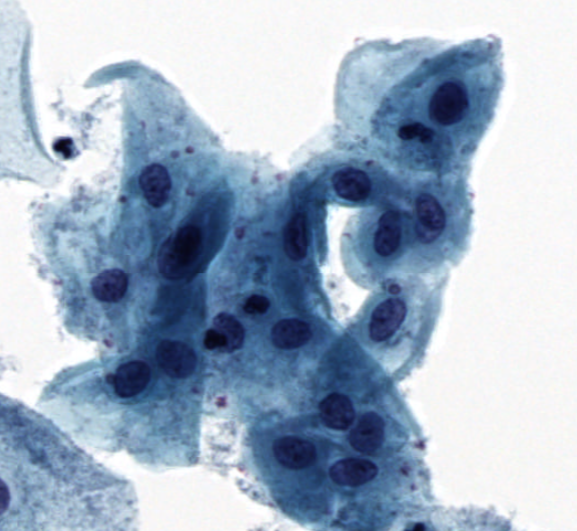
Papanicolaou-stained cervical cytology.
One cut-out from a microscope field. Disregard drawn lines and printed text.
Squamous metaplasia. Category: non-neoplastic finding.